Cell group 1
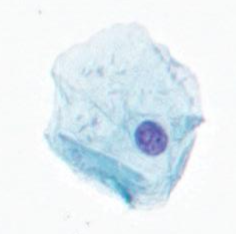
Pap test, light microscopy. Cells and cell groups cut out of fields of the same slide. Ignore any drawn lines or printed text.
Intermediate squamous cell(s).
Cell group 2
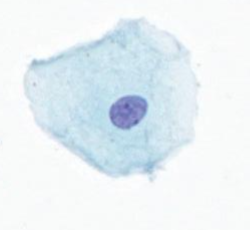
Read as intermediate squamous cell(s).
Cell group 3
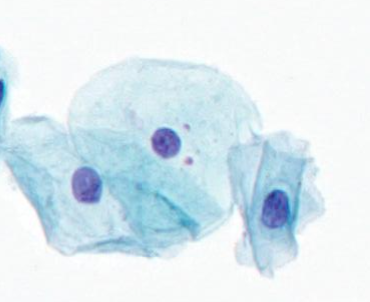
This shows intermediate squamous cell(s).
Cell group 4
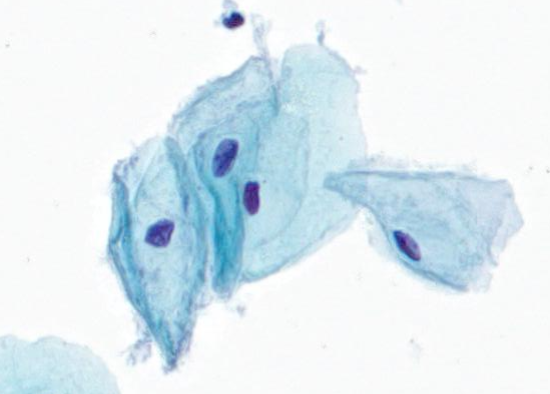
Intermediate squamous cell(s).
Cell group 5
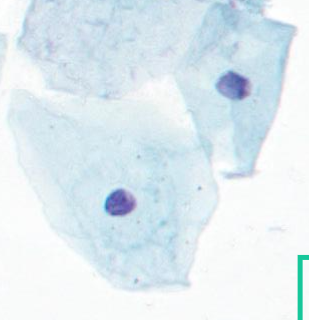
Read as intermediate squamous cell(s).
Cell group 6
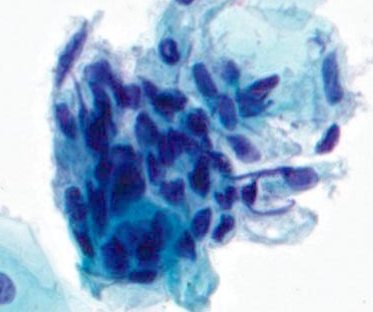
Read as endocervical cell(s).